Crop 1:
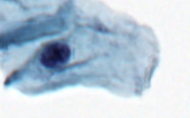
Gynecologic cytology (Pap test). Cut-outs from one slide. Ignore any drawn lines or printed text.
Finding: intermediate squamous cell(s)
Category: normal cellular component
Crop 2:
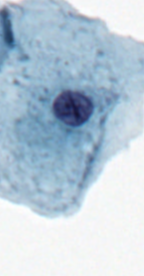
Finding: intermediate squamous cell(s)
Category: normal cellular component